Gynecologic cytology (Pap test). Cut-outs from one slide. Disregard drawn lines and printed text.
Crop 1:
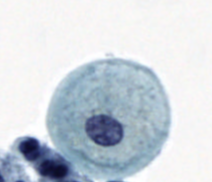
The finding here is squamous metaplasia.
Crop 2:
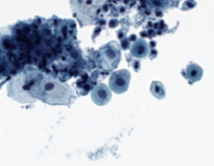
Seen here: squamous metaplasia (category: non-neoplastic finding).
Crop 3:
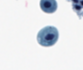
The finding here is squamous metaplasia.
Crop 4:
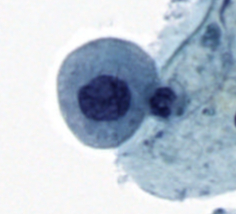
Squamous metaplasia. Category: non-neoplastic finding.
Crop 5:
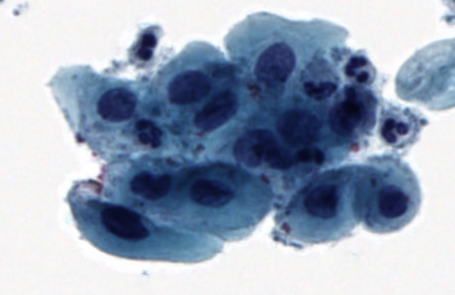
The finding here is squamous metaplasia.
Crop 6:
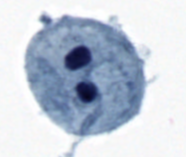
This shows squamous metaplasia.
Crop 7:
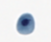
Squamous metaplasia. Category: non-neoplastic finding.
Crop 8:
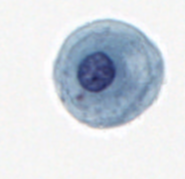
Interpretation: squamous metaplasia.